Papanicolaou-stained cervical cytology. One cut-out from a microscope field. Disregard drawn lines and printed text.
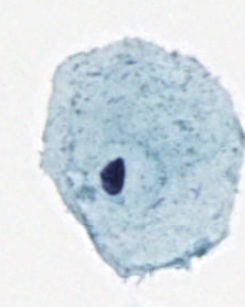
This shows intermediate squamous cell(s).